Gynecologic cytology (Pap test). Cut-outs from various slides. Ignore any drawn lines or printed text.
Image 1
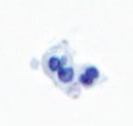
The finding here is polymorphonuclear neutrophil(s).
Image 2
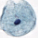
This shows intermediate squamous cell(s).
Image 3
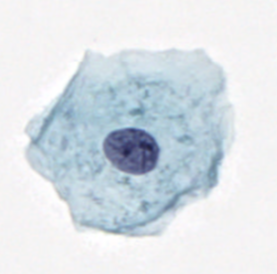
Read as intermediate squamous cell(s).
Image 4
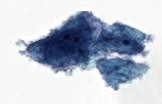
Read as Gardnerella vaginalis.
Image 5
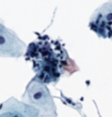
Fungal organisms morphologically consistent with Candida spp.